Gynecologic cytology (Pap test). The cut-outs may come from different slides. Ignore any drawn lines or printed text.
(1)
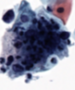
{"finding": "endocervical cell(s)", "category": "normal cellular component"}
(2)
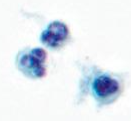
{"finding": "neutrophil(s)"}